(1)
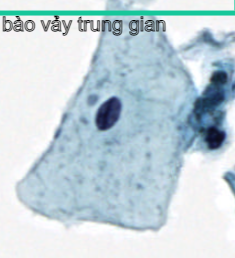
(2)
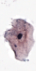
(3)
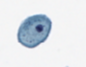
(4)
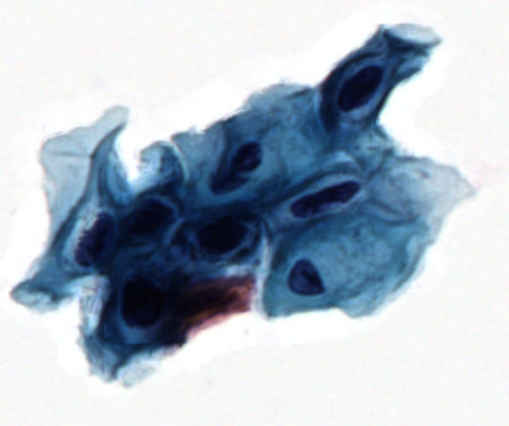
Pap test, light microscopy.
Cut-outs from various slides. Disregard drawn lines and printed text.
Image 1: intermediate squamous cell(s)
Image 2: superficial squamous cell(s)
Image 3: squamous metaplasia
Image 4: low-grade squamous intraepithelial lesion (LSIL)